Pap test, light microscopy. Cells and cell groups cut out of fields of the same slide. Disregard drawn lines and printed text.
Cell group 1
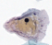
Read as superficial squamous cell(s).
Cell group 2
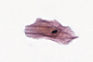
Read as superficial squamous cell(s).
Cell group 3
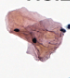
The finding here is superficial squamous cell(s).